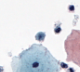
Gynecologic cytology (Pap test).
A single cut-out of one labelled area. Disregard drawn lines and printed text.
Finding: Trichomonas vaginalis
Category: organism